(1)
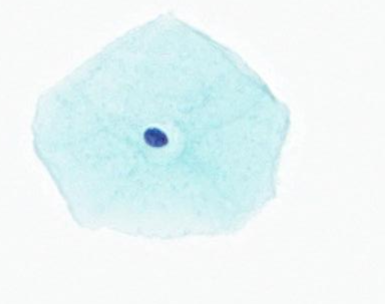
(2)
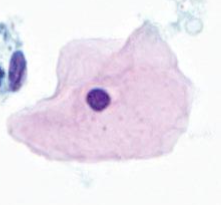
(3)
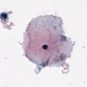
Pap test, light microscopy.
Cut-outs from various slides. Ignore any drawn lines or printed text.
{"image_1": "intermediate squamous cell(s)", "image_2": "superficial squamous cell(s)", "image_3": "superficial squamous cell(s)"}